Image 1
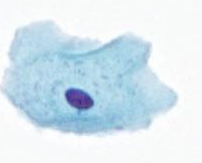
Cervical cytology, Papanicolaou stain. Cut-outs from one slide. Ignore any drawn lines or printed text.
Intermediate squamous cell(s).
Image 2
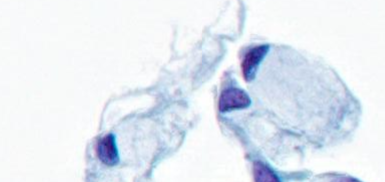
Endocervical cell(s).
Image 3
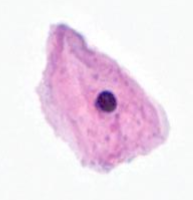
Seen here: superficial squamous cell(s) (category: normal cellular component).
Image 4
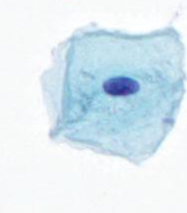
Intermediate squamous cell(s).
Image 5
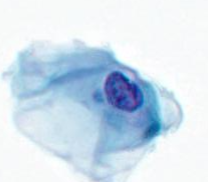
The finding here is atypical squamous cells of undetermined significance (ASC-US).
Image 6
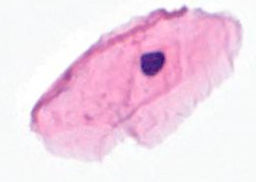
Interpretation: superficial squamous cell(s).